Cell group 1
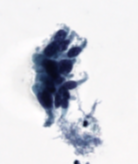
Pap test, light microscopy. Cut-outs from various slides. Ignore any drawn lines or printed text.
This shows adenocarcinoma in situ (AIS).
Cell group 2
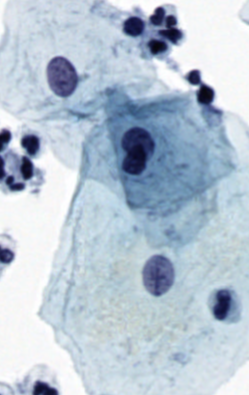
Read as intermediate squamous cell(s).
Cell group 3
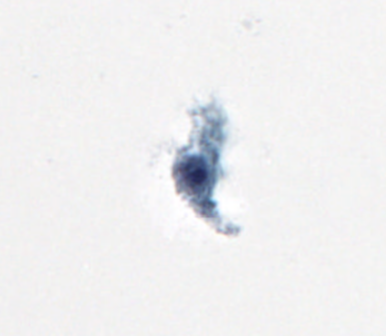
Interpretation: Trichomonas vaginalis.